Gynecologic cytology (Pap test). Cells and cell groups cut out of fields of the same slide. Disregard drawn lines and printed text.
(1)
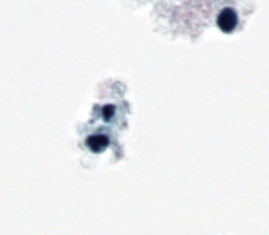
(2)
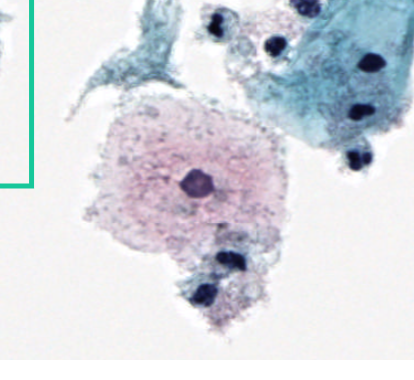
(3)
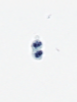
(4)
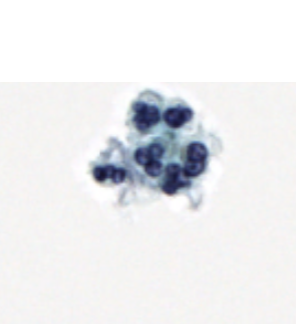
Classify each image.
Image 1: polymorphonuclear neutrophil(s)
Image 2: superficial squamous cell(s)
Image 3: polymorphonuclear neutrophil(s)
Image 4: polymorphonuclear neutrophil(s)